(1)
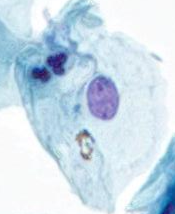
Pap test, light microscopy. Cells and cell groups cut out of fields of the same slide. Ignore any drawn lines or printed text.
Interpretation: intermediate squamous cell(s).
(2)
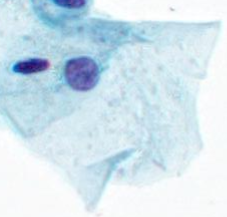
Interpretation: intermediate squamous cell(s).
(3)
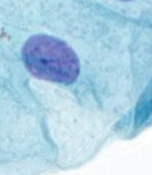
Interpretation: atypical squamous cells of undetermined significance (ASC-US).
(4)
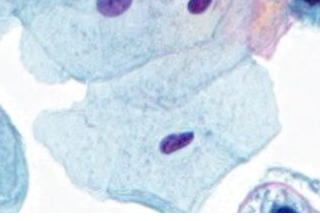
Superficial squamous cell(s). Category: normal cellular component.
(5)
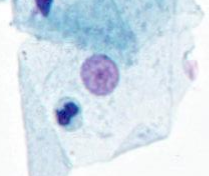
Interpretation: intermediate squamous cell(s).
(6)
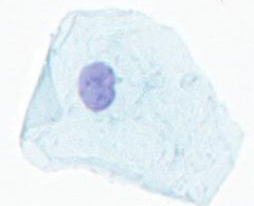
Read as intermediate squamous cell(s).
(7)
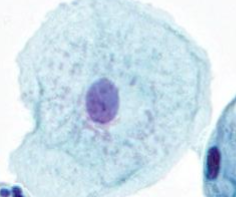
The finding here is intermediate squamous cell(s).
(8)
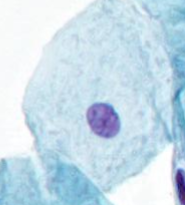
Intermediate squamous cell(s).